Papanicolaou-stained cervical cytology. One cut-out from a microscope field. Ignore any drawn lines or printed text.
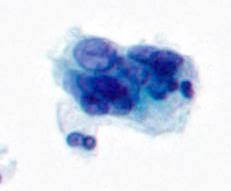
Atypical endocervical cells, favor neoplastic. Category: epithelial cell abnormality, glandular.